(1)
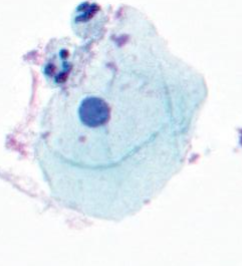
Pap test, light microscopy.
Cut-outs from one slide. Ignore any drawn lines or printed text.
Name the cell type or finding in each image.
Seen here: intermediate squamous cell(s) (category: normal cellular component).
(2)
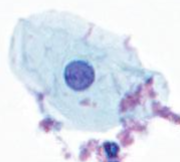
The finding here is intermediate squamous cell(s).